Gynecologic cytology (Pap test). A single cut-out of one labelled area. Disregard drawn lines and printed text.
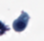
The finding here is squamous metaplasia.